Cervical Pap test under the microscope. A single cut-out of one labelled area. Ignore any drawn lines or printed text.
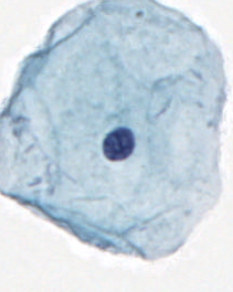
This shows superficial squamous cell(s).